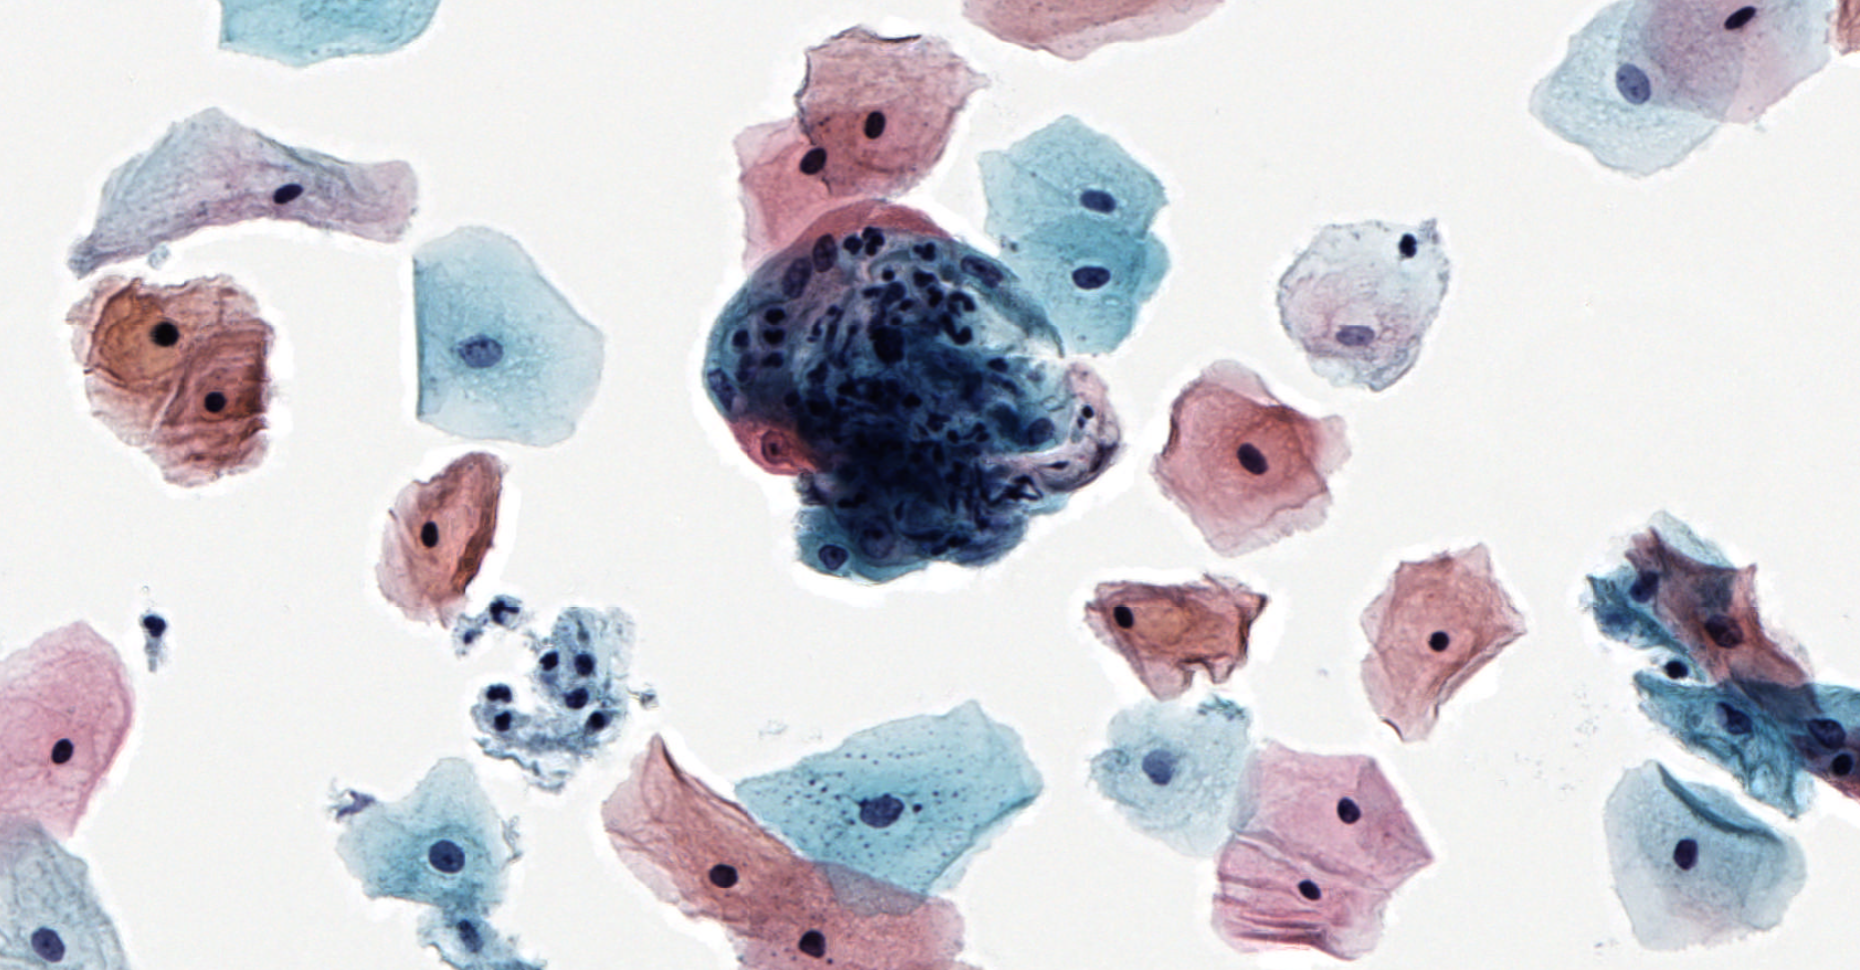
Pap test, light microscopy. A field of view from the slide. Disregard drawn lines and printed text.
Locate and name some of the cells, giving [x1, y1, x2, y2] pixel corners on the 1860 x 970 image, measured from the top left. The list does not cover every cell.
- [0, 624, 170, 835]: superficial squamous cell(s)
- [50, 255, 308, 509]: superficial squamous cell(s)
- [285, 724, 608, 966]: intermediate squamous cell(s)
- [355, 233, 656, 448]: intermediate squamous cell(s)
- [495, 588, 647, 694]: neutrophil(s)
- [735, 701, 1045, 907]: intermediate squamous cell(s)
- [780, 4, 1011, 194]: superficial squamous cell(s)
- [1063, 678, 1276, 891]: intermediate squamous cell(s)
- [1330, 534, 1563, 758]: superficial squamous cell(s)
- [1500, 0, 1765, 235]: intermediate squamous cell(s)
- [1554, 771, 1831, 970]: intermediate squamous cell(s)